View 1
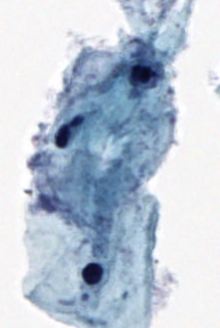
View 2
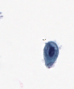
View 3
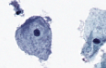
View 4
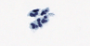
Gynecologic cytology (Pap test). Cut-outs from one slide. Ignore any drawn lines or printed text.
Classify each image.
View 1: intermediate squamous cell(s)
View 2: parabasal cell(s)
View 3: Gardnerella vaginalis (shift in flora suggestive of bacterial vaginosis)
View 4: polymorphonuclear neutrophil(s)